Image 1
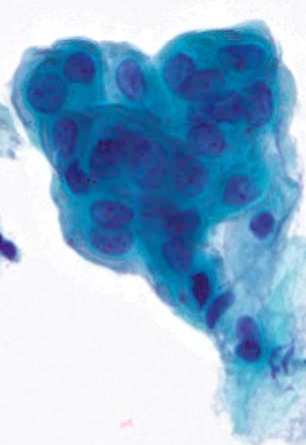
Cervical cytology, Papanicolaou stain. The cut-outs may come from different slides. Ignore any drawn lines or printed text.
Seen here: parabasal cell(s) (category: normal cellular component).
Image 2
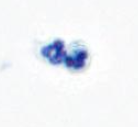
The finding here is polymorphonuclear neutrophil(s).
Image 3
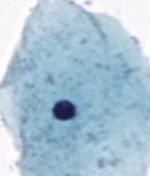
Read as superficial squamous cell(s).
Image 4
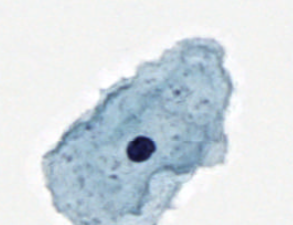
This shows intermediate squamous cell(s).